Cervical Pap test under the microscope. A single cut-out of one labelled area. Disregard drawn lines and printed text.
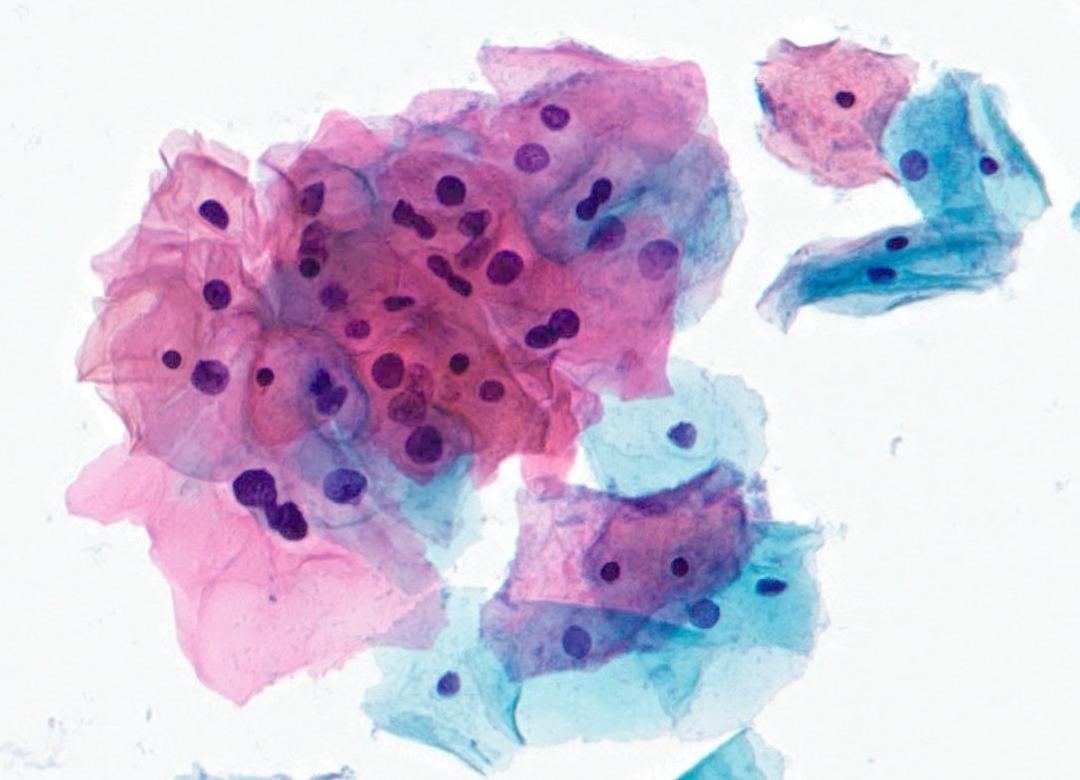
Finding: ASC-US
Category: epithelial cell abnormality, squamous